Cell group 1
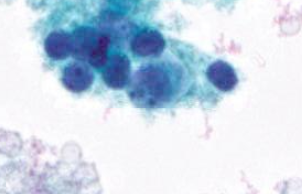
Pap test, light microscopy.
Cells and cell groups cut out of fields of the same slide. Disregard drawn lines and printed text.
Finding: endocervical adenocarcinoma
Category: epithelial cell abnormality, glandular
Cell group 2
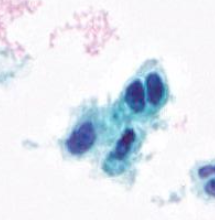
Finding: HSIL
Category: epithelial cell abnormality, squamous
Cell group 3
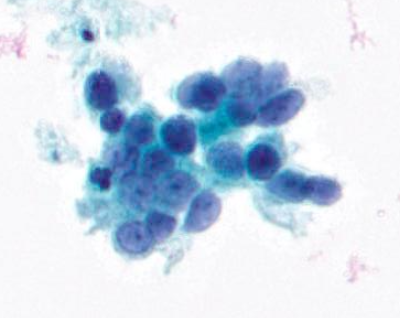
Finding: adenocarcinoma, NOS
Category: epithelial cell abnormality, glandular
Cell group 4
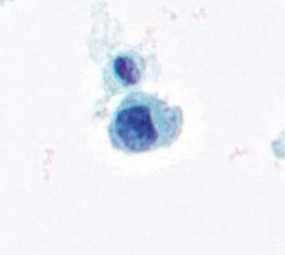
Finding: HSIL
Category: epithelial cell abnormality, squamous